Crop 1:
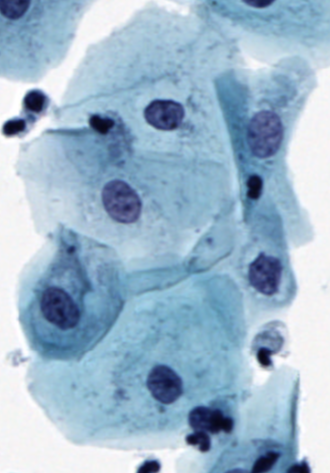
Gynecologic cytology (Pap test).
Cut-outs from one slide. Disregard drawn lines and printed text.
Intermediate squamous cell(s). Category: normal cellular component.
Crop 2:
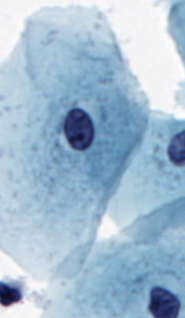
Read as intermediate squamous cell(s).
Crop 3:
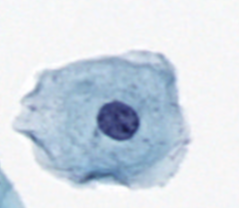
The finding here is intermediate squamous cell(s).
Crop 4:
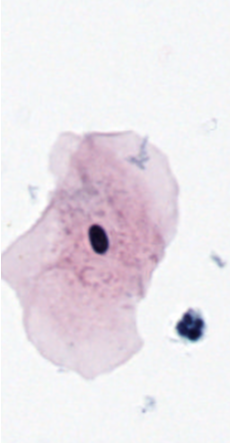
Superficial squamous cell(s).
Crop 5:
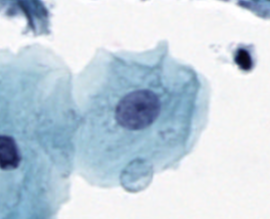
Intermediate squamous cell(s).
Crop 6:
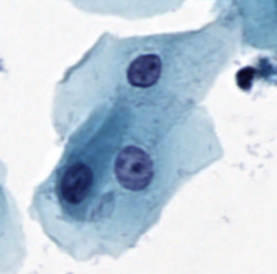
Seen here: intermediate squamous cell(s) (category: normal cellular component).
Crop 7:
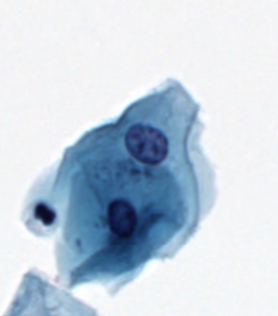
Interpretation: intermediate squamous cell(s).
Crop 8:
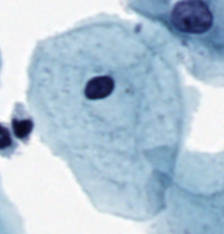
Read as superficial squamous cell(s).